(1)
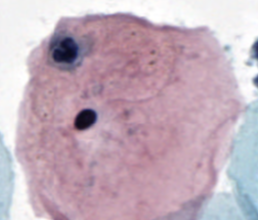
Papanicolaou-stained cervical cytology.
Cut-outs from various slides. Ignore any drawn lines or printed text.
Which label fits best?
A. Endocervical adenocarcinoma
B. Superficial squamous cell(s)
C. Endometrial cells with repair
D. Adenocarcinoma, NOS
B. Superficial squamous cell(s)
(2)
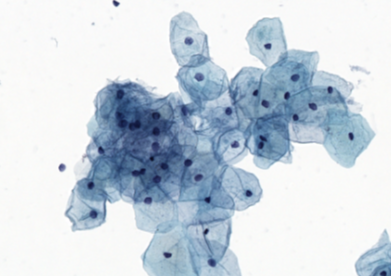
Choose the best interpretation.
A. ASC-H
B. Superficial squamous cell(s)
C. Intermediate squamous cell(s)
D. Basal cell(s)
B. Superficial squamous cell(s)
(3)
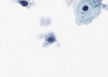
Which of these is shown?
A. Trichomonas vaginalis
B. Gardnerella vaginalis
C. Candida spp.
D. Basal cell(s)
A. Trichomonas vaginalis